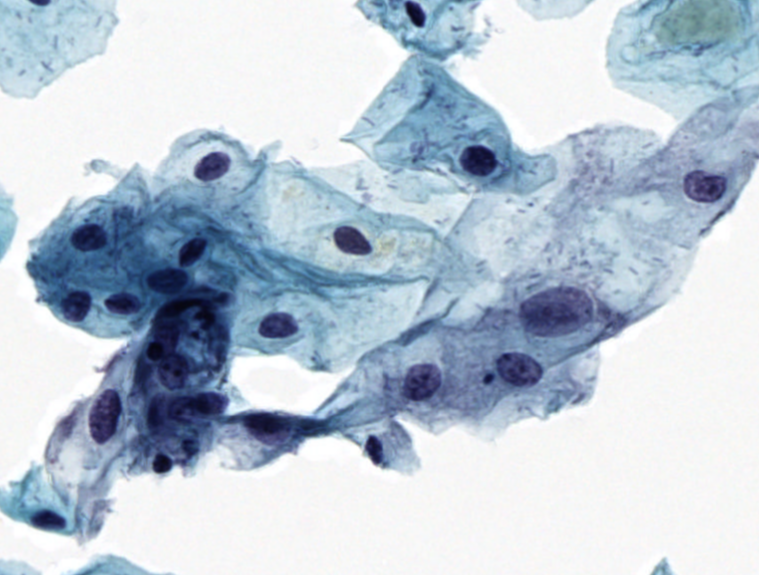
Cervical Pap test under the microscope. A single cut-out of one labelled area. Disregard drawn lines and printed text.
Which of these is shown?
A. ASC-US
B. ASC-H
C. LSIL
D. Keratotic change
A. ASC-US